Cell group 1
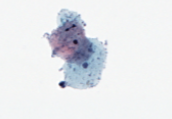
Pap test, light microscopy.
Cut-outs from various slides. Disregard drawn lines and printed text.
The finding here is Gardnerella vaginalis.
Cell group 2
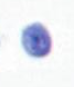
The finding here is lymphocyte(s).
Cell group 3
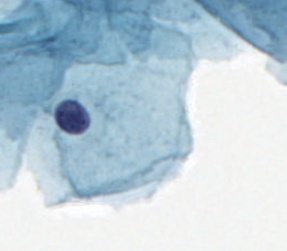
The finding here is intermediate squamous cell(s).
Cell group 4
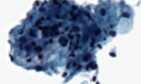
Interpretation: neutrophil(s).
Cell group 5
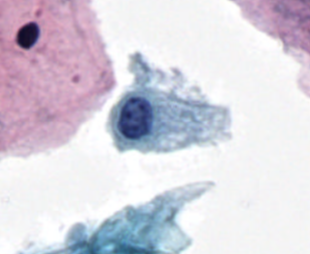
The finding here is endocervical cell(s).
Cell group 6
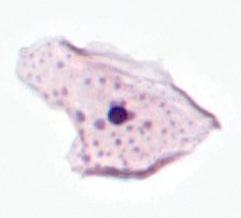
The finding here is superficial squamous cell(s).